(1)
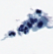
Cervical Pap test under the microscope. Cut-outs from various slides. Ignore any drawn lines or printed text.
Finding: neutrophil(s)
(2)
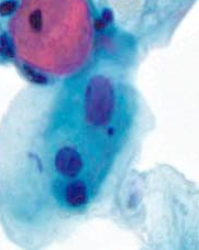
Finding: squamous metaplasia
Category: non-neoplastic finding
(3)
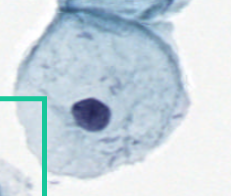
Finding: intermediate squamous cell(s)
Category: normal cellular component
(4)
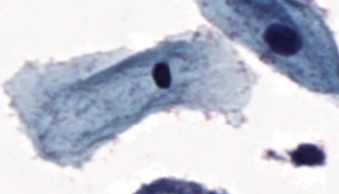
Finding: superficial squamous cell(s)
Category: normal cellular component